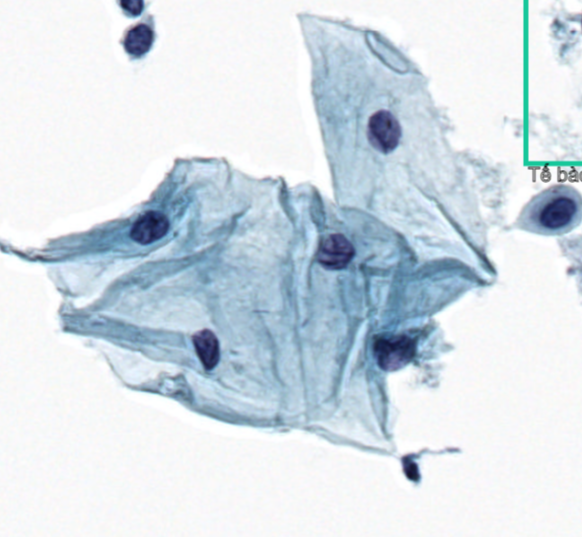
Gynecologic cytology (Pap test).
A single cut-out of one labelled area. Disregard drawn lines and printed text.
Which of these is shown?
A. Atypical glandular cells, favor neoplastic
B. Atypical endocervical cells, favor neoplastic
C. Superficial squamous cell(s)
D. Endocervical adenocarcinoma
C. Superficial squamous cell(s)